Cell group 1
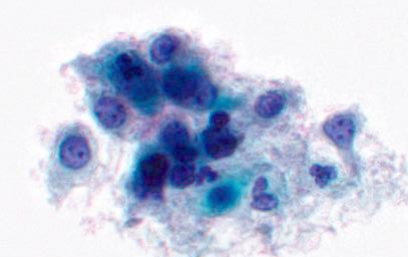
Cervical Pap test under the microscope.
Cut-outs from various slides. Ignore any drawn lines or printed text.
{"finding": "HSIL", "category": "epithelial cell abnormality, squamous"}
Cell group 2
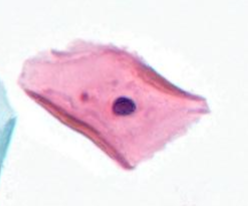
{"finding": "superficial squamous cell(s)", "category": "normal cellular component"}
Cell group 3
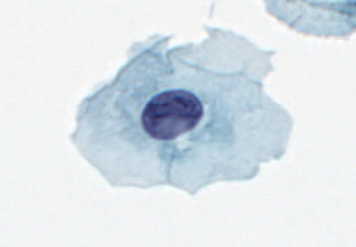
{"finding": "ASC-US", "category": "epithelial cell abnormality, squamous"}